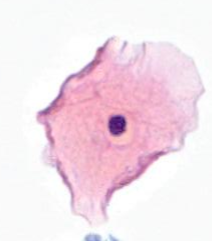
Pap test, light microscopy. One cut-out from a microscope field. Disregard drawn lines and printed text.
Superficial squamous cell(s). Category: normal cellular component.